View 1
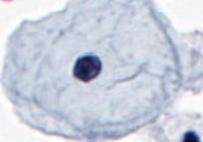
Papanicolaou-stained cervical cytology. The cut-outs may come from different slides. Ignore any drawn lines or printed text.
Finding: intermediate squamous cell(s)
Category: normal cellular component
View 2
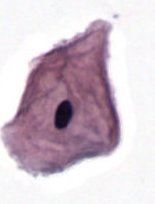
Finding: superficial squamous cell(s)
Category: normal cellular component
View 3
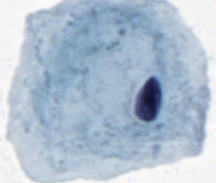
Finding: superficial squamous cell(s)
Category: normal cellular component
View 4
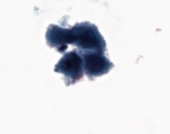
Finding: HSV-infected cell(s)
Category: organism
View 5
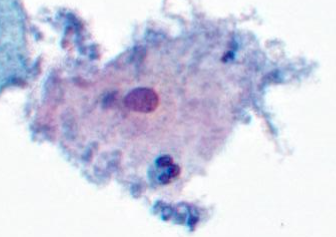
Finding: Gardnerella vaginalis
Category: organism
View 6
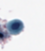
Finding: basal cell(s)
Category: normal cellular component